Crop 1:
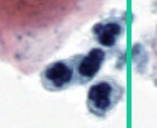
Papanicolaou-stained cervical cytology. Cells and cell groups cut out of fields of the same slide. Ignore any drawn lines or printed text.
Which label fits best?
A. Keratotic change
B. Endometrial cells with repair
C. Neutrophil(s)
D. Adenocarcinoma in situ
C. Neutrophil(s)
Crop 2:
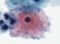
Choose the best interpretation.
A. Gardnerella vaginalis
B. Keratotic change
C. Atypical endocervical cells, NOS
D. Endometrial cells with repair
A. Gardnerella vaginalis